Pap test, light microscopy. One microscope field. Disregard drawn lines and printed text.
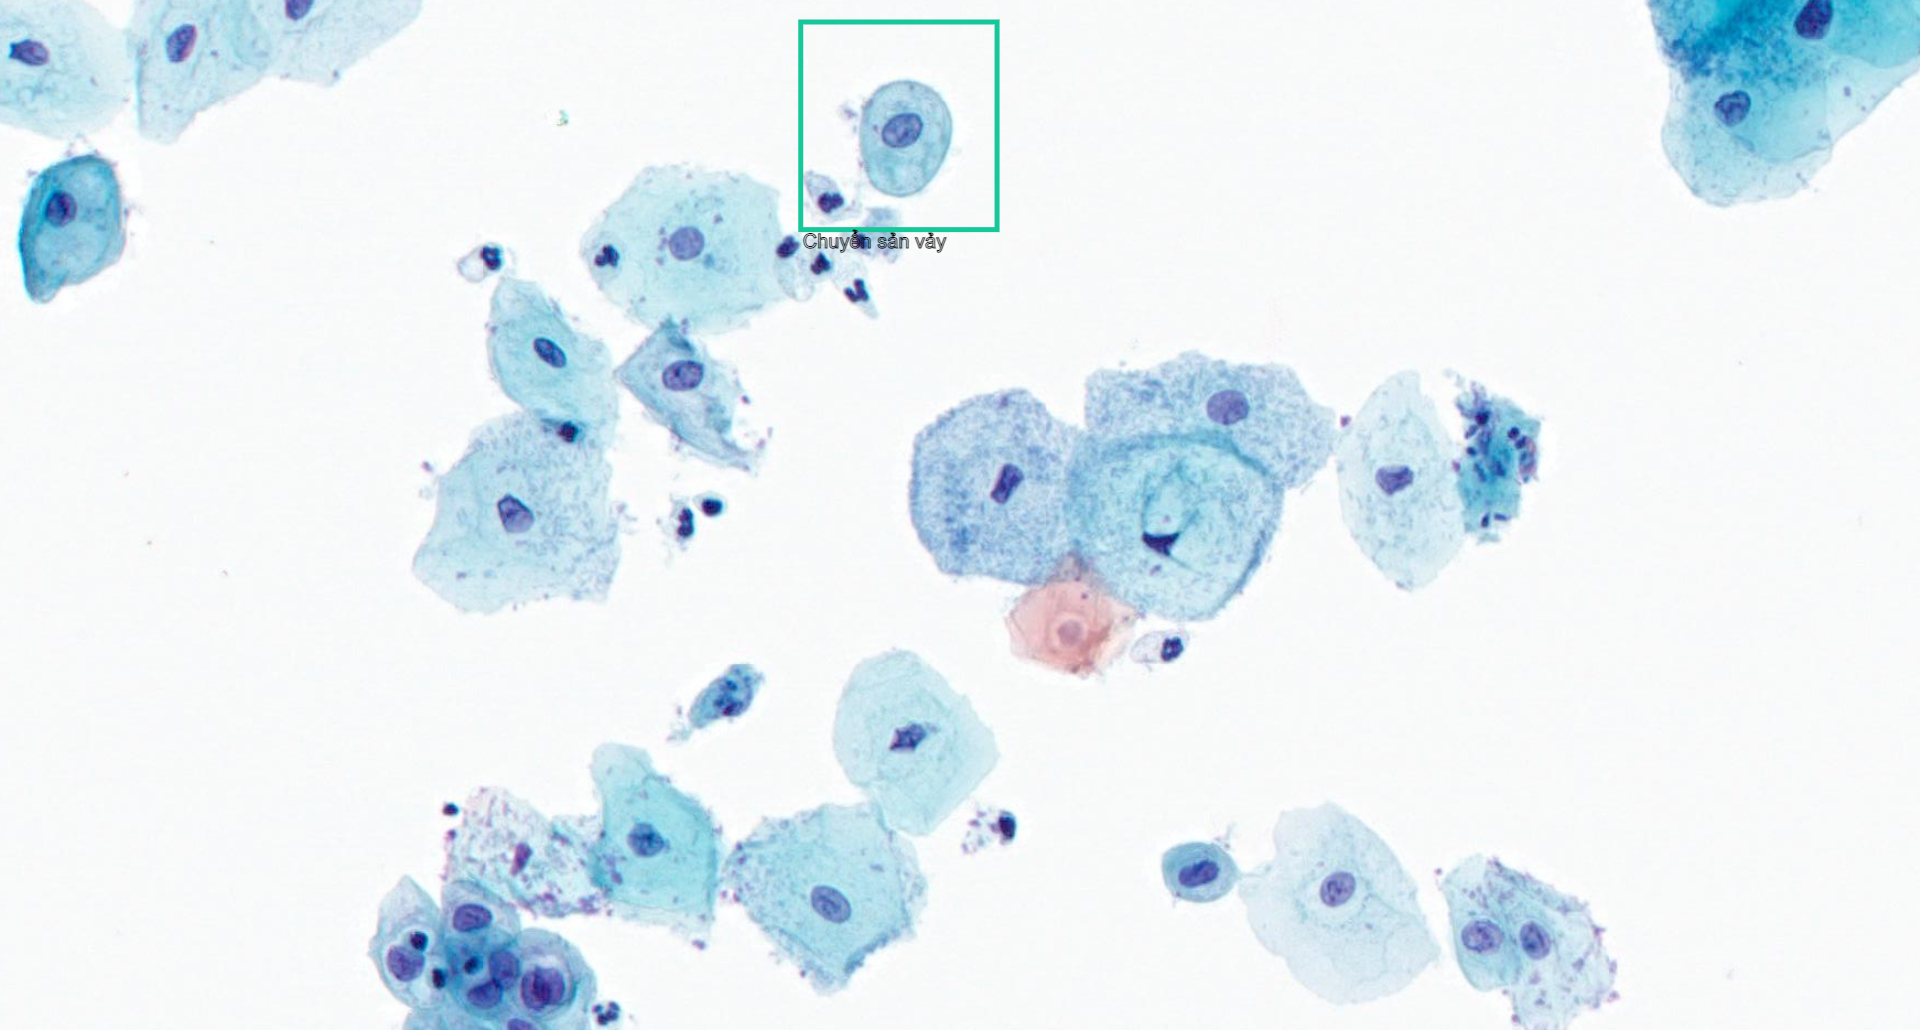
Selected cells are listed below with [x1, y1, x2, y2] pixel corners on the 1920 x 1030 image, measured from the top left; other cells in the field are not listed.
1. Squamous metaplasia: [0, 126, 180, 322]
2. HSIL: [295, 850, 677, 1024]
3. Atypical squamous cells of undetermined significance (ASC-US): [382, 869, 578, 1013]
4. Gardnerella vaginalis (shift in flora suggestive of bacterial vaginosis): [409, 421, 633, 619]
5. Gardnerella vaginalis (shift in flora suggestive of bacterial vaginosis): [722, 800, 972, 984]
6. Squamous metaplasia: [801, 22, 997, 230]
7. Squamous metaplasia: [839, 76, 996, 214]
8. Gardnerella vaginalis (shift in flora suggestive of bacterial vaginosis): [919, 361, 1357, 606]
9. Squamous metaplasia: [1130, 823, 1268, 911]
10. Gardnerella vaginalis (shift in flora suggestive of bacterial vaginosis): [1455, 854, 1614, 1020]
11. Gardnerella vaginalis (shift in flora suggestive of bacterial vaginosis): [1655, 6, 1888, 223]